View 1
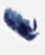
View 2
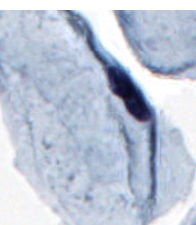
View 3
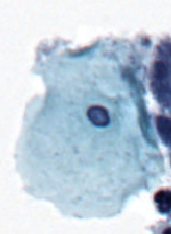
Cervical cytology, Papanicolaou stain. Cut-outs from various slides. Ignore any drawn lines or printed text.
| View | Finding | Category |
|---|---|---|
| 1 | endocervical glandular cell(s) | normal cellular component |
| 2 | superficial squamous cell(s) | normal cellular component |
| 3 | intermediate squamous cell(s) | normal cellular component |